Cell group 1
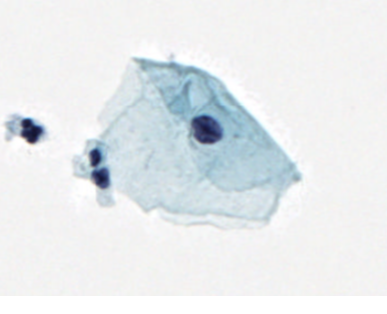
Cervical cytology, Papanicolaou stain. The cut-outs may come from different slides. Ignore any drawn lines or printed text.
Intermediate squamous cell(s). Category: normal cellular component.
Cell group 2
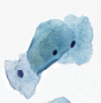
The finding here is superficial squamous cell(s).
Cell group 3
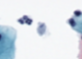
Trichomonas vaginalis.